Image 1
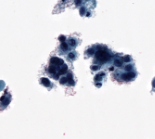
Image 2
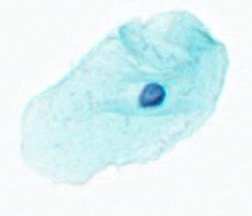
Papanicolaou-stained cervical cytology.
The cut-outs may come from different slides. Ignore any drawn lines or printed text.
Image 1: ASC-H
Image 2: intermediate squamous cell(s)